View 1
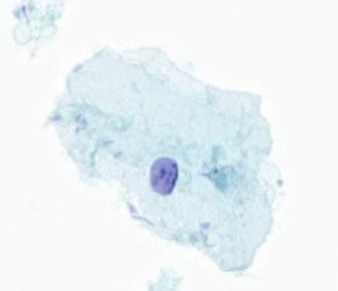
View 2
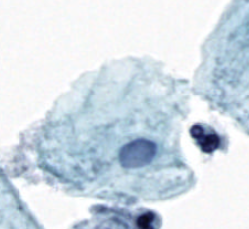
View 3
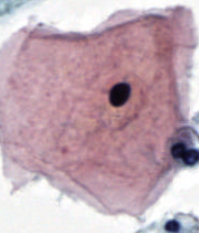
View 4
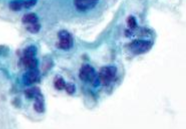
Cervical cytology, Papanicolaou stain.
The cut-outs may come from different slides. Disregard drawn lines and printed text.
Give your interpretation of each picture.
View 1: intermediate squamous cell(s)
View 2: intermediate squamous cell(s)
View 3: superficial squamous cell(s)
View 4: polymorphonuclear neutrophil(s)